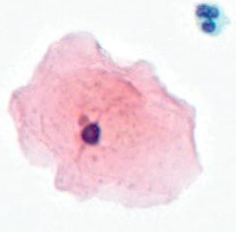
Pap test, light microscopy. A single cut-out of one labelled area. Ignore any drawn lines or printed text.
{"finding": "superficial squamous cell(s)", "category": "normal cellular component"}